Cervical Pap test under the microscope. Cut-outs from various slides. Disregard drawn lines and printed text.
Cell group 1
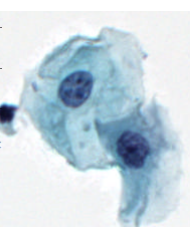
The finding here is intermediate squamous cell(s).
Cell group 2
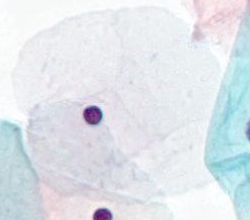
Read as superficial squamous cell(s).